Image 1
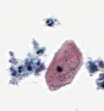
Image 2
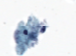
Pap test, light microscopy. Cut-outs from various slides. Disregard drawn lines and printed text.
Image 1: superficial squamous cell(s)
Image 2: shift in flora suggestive of bacterial vaginosis